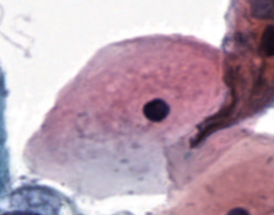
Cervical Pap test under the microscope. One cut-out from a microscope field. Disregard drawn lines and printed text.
This shows superficial squamous cell(s).